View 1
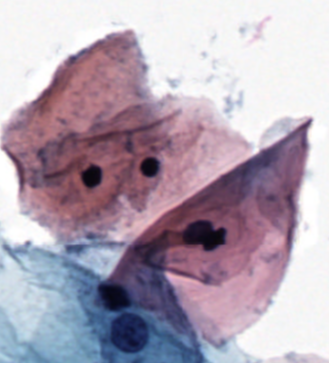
Papanicolaou-stained cervical cytology.
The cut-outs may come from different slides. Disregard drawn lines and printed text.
Interpretation: shift in flora suggestive of bacterial vaginosis.
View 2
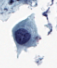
This shows high-grade squamous intraepithelial lesion (HSIL).